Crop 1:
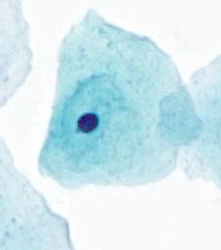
Gynecologic cytology (Pap test).
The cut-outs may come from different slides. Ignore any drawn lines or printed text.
Finding: superficial squamous cell(s)
Category: normal cellular component
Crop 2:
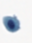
Finding: squamous metaplasia
Category: non-neoplastic finding
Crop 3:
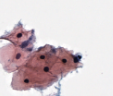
Finding: superficial squamous cell(s)
Category: normal cellular component
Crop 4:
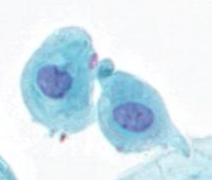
Finding: squamous metaplasia
Category: non-neoplastic finding
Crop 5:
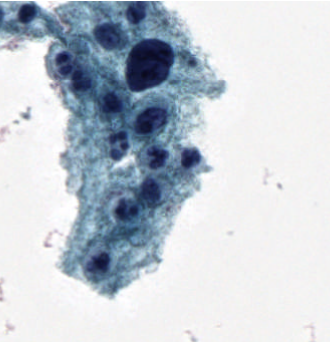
Finding: high-grade squamous intraepithelial lesion (HSIL)
Category: epithelial cell abnormality, squamous
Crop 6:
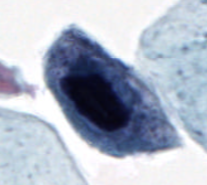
Finding: high-grade squamous intraepithelial lesion (HSIL)
Category: epithelial cell abnormality, squamous